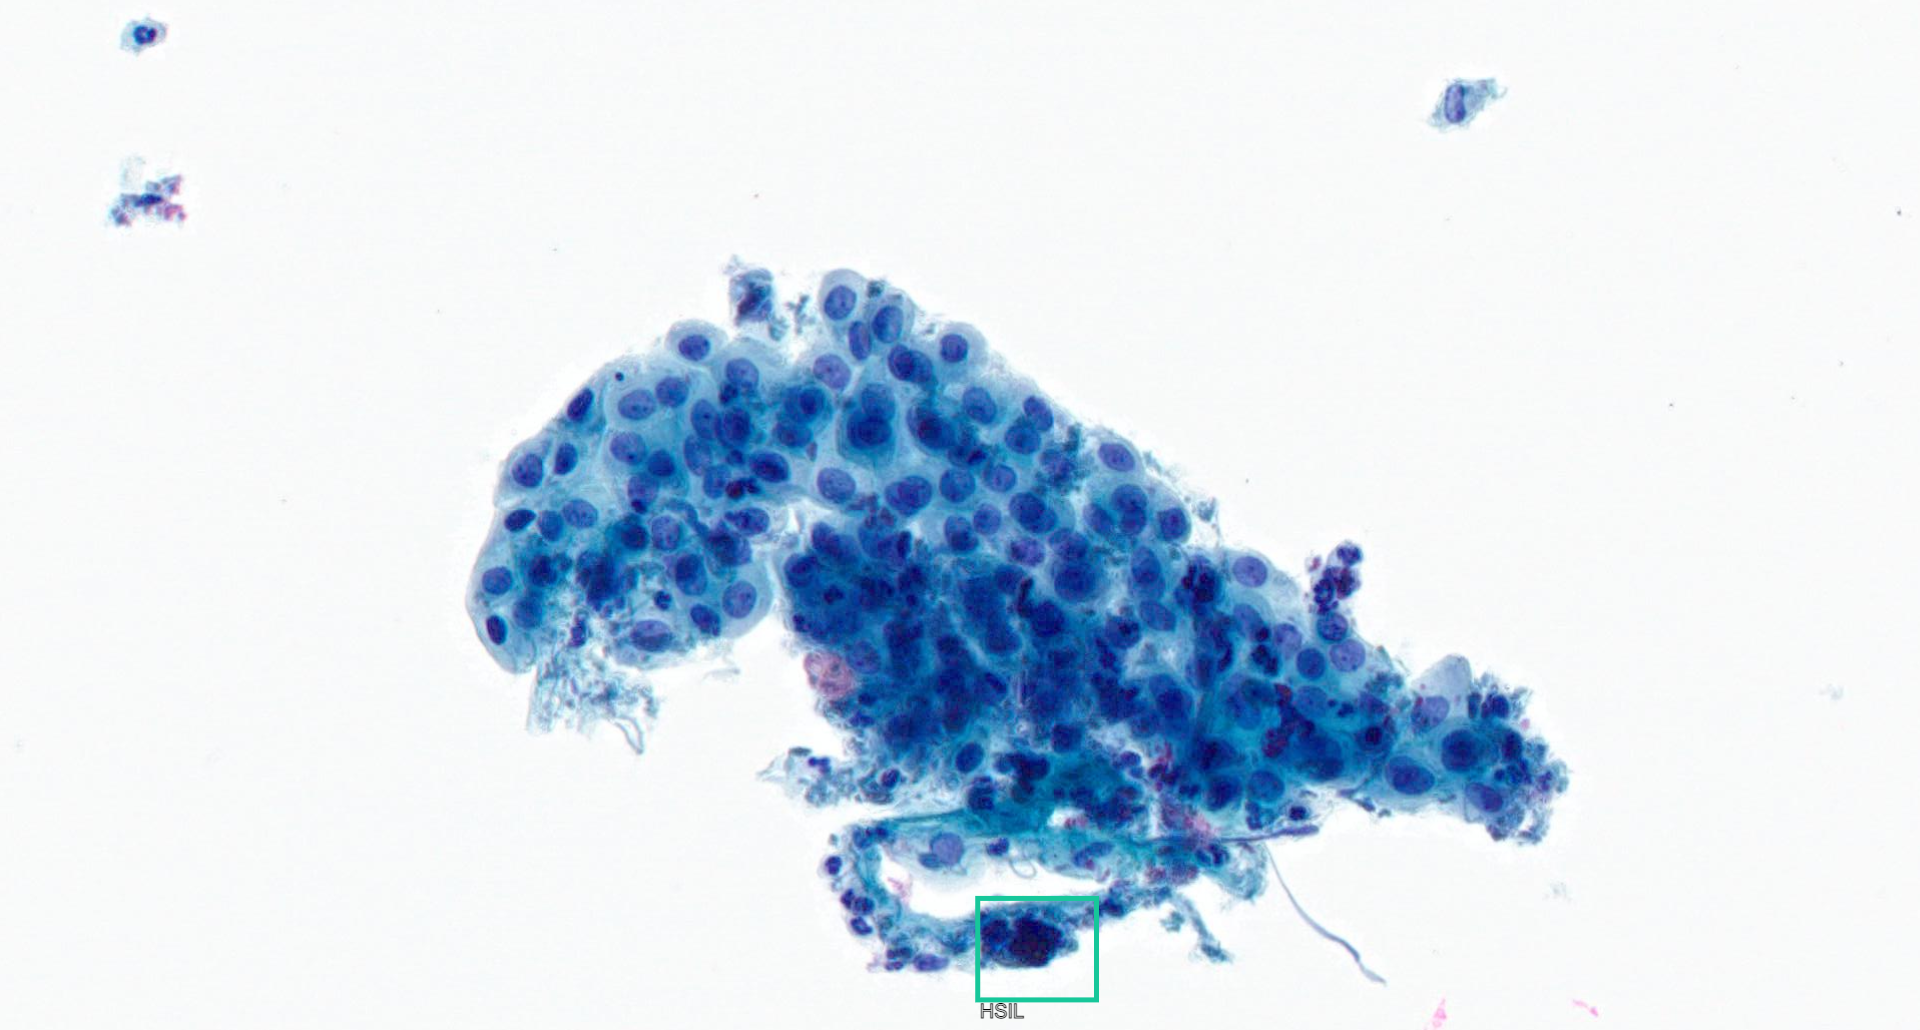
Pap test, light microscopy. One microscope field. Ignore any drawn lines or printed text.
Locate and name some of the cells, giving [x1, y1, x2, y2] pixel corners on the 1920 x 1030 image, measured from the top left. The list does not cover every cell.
Atypical squamous cells, cannot exclude HSIL (ASC-H) at [1365, 652, 1580, 858]